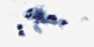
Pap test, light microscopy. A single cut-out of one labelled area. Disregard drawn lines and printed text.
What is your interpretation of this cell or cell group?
Neutrophil(s).